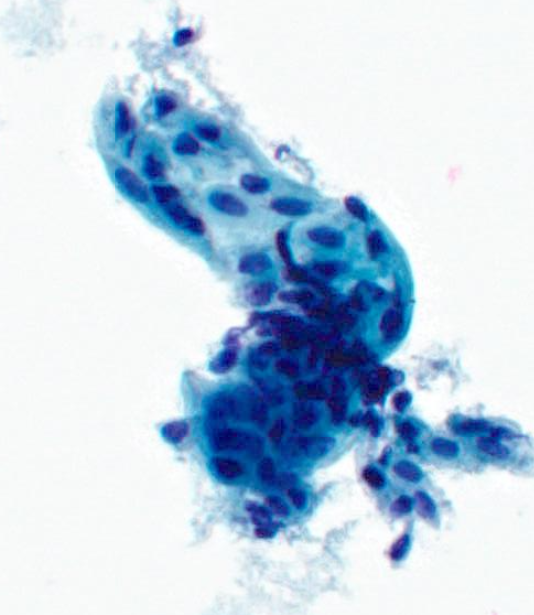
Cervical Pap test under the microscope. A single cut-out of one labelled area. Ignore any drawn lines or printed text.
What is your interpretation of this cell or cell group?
Parabasal cell(s).